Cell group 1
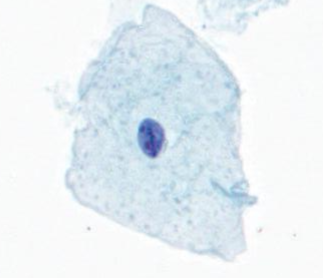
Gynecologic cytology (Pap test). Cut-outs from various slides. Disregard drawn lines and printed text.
Seen here: intermediate squamous cell(s) (category: normal cellular component).
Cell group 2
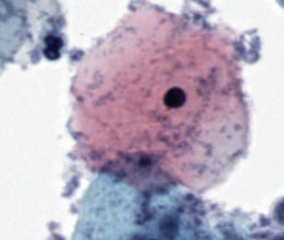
Interpretation: Gardnerella vaginalis.
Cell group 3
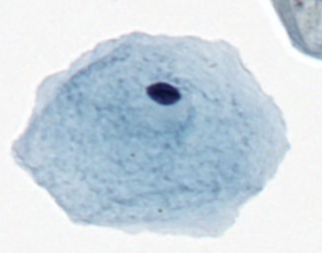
Read as intermediate squamous cell(s).
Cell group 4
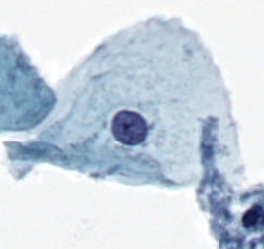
The finding here is intermediate squamous cell(s).
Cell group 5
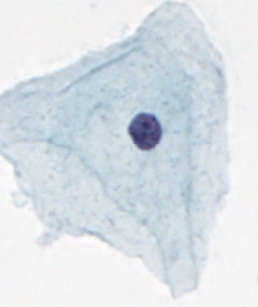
Interpretation: intermediate squamous cell(s).